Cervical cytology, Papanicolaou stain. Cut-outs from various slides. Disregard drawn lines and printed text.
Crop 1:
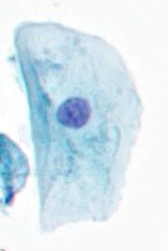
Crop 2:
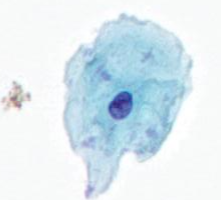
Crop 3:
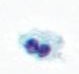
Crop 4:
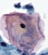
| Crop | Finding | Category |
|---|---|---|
| 1 | intermediate squamous cell(s) | normal cellular component |
| 2 | intermediate squamous cell(s) | normal cellular component |
| 3 | neutrophil(s) | - |
| 4 | superficial squamous cell(s) | normal cellular component |